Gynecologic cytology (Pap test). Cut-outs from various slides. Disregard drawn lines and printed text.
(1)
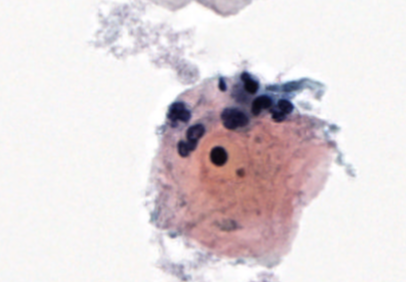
Finding: superficial squamous cell(s)
Category: normal cellular component
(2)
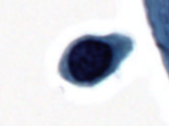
Finding: HSIL
Category: epithelial cell abnormality, squamous
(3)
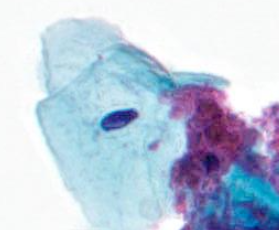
Finding: superficial squamous cell(s)
Category: normal cellular component